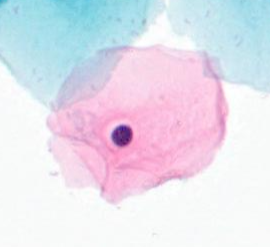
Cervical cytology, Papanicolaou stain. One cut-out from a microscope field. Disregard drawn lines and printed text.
Finding: superficial squamous cell(s)
Category: normal cellular component